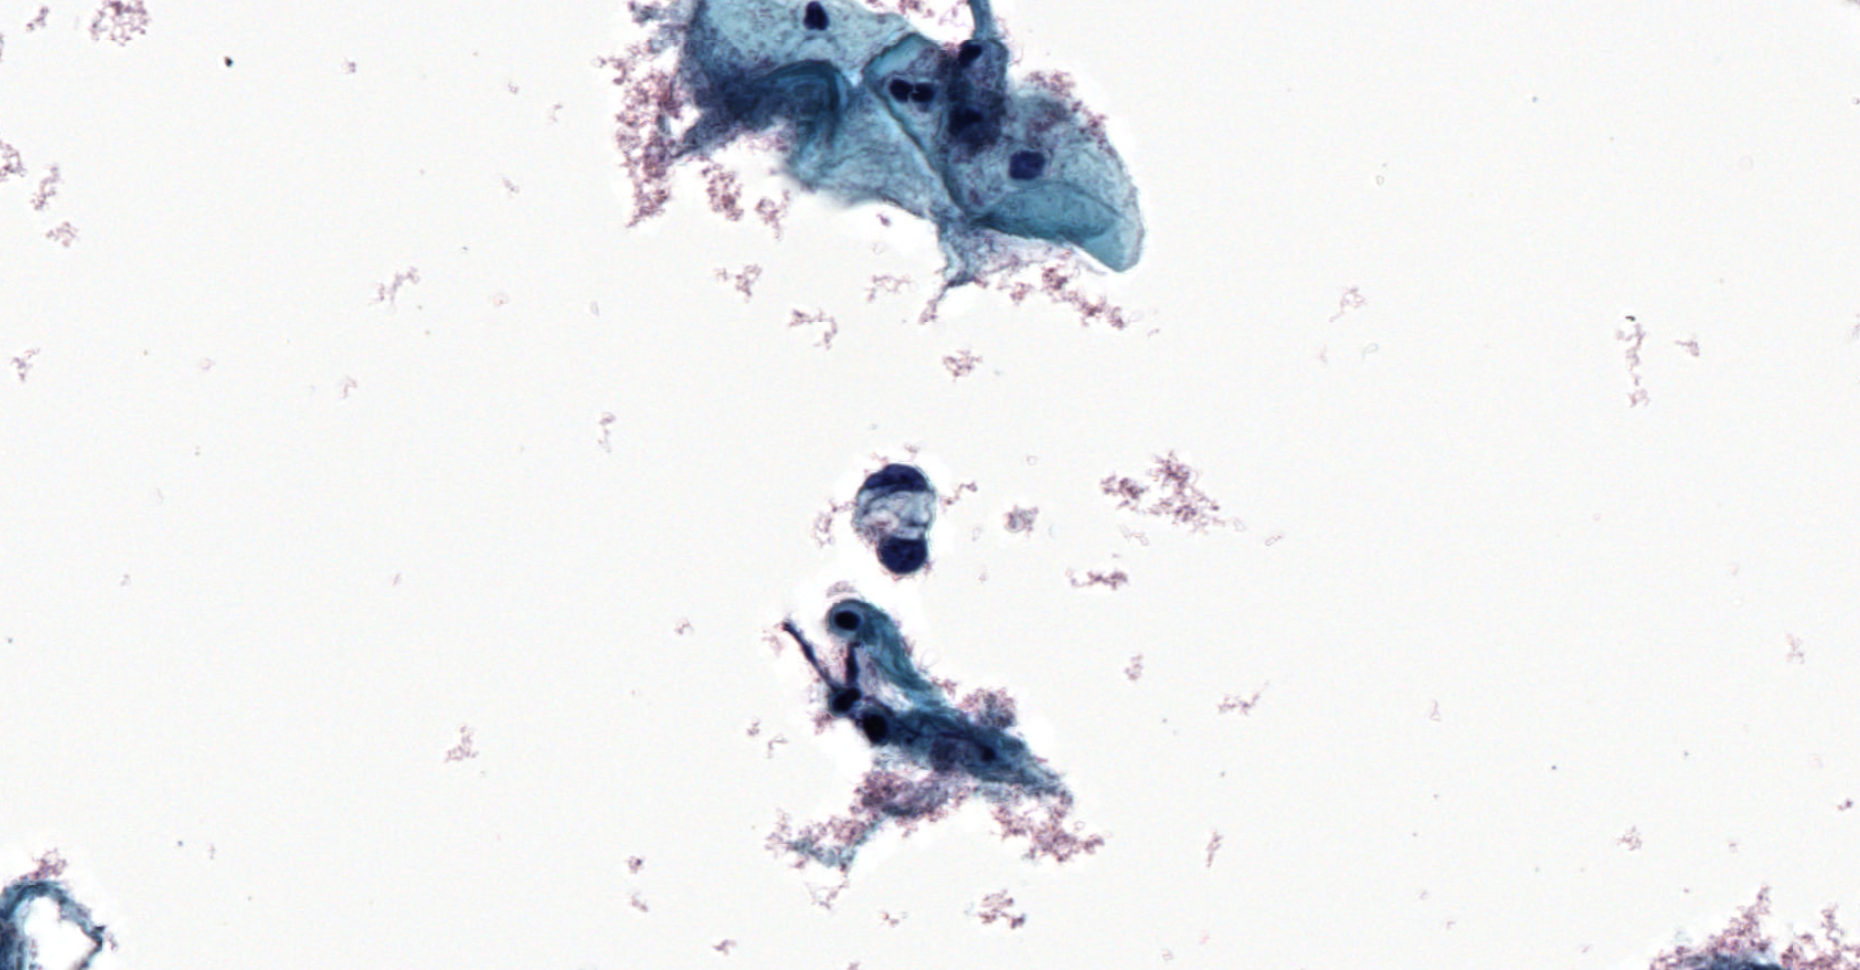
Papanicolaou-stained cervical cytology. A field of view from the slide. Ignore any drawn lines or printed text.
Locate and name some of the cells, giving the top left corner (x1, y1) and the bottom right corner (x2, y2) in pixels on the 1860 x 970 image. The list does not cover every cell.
1. Intermediate squamous cell(s): x1=662, y1=0, x2=1320, y2=298